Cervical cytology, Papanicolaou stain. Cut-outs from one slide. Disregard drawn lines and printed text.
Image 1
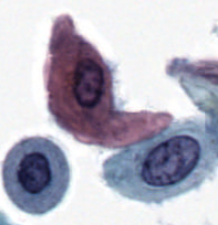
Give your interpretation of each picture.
Interpretation: high-grade squamous intraepithelial lesion (HSIL).
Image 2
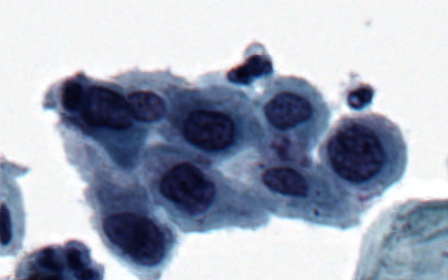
High-grade squamous intraepithelial lesion (HSIL).
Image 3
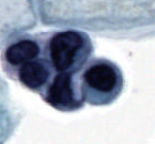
Read as high-grade squamous intraepithelial lesion (HSIL).
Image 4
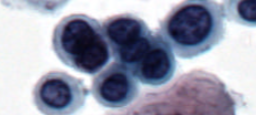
Seen here: high-grade squamous intraepithelial lesion (HSIL) (category: epithelial cell abnormality, squamous).
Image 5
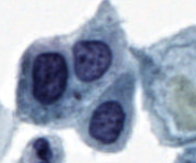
The finding here is high-grade squamous intraepithelial lesion (HSIL).
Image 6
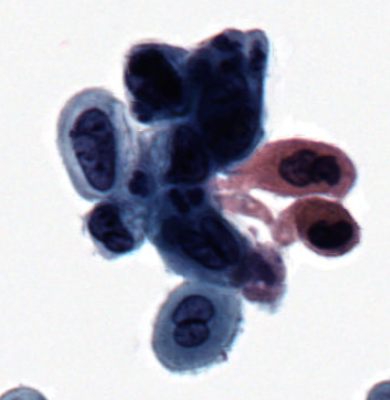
Interpretation: high-grade squamous intraepithelial lesion (HSIL).
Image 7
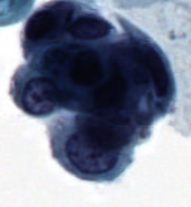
The finding here is high-grade squamous intraepithelial lesion (HSIL).
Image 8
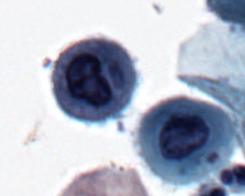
This shows high-grade squamous intraepithelial lesion (HSIL).